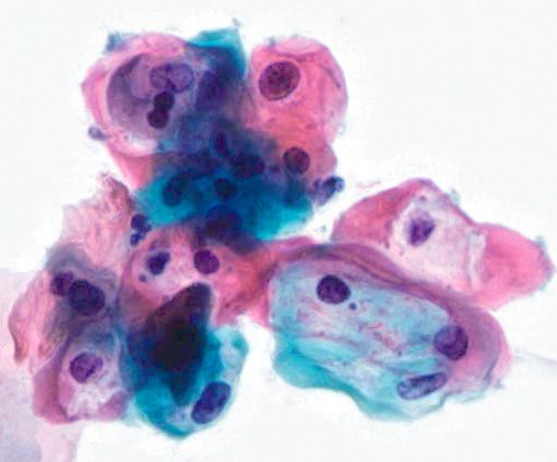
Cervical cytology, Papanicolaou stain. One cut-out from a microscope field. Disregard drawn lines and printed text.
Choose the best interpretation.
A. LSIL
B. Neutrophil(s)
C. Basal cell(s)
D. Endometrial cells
A. LSIL